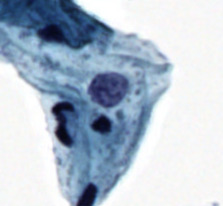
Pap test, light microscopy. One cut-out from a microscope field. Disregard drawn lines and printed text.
The finding here is intermediate squamous cell(s).